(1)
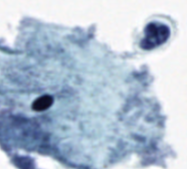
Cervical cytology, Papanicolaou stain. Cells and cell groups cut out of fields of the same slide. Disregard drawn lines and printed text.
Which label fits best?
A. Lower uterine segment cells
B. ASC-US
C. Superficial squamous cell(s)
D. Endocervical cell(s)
C. Superficial squamous cell(s)
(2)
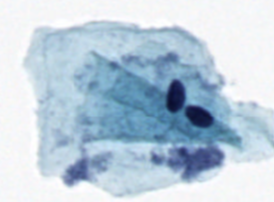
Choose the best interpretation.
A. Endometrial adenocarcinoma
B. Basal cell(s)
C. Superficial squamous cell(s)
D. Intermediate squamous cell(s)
C. Superficial squamous cell(s)
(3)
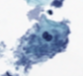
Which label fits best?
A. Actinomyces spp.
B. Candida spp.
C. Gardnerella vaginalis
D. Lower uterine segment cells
C. Gardnerella vaginalis